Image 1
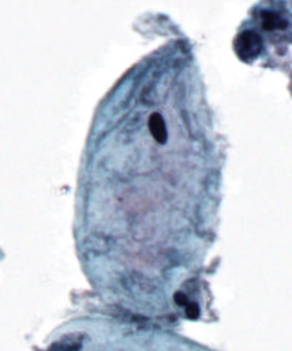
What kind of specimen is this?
Pap test, light microscopy.
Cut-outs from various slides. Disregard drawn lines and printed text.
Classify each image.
This shows superficial squamous cell(s).
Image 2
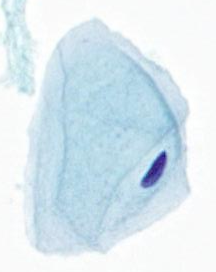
Superficial squamous cell(s). Category: normal cellular component.
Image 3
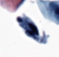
Read as endocervical cell(s).
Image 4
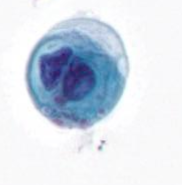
HSIL.
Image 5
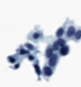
Endocervical cell(s). Category: normal cellular component.